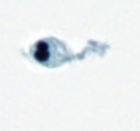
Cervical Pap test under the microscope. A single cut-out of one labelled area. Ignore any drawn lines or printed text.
Finding: polymorphonuclear neutrophil(s)